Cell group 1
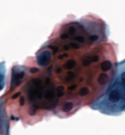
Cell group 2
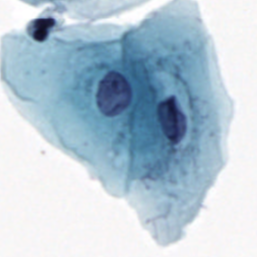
Cervical cytology, Papanicolaou stain.
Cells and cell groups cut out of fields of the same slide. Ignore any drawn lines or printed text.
Cell group 1: LSIL
Cell group 2: intermediate squamous cell(s)